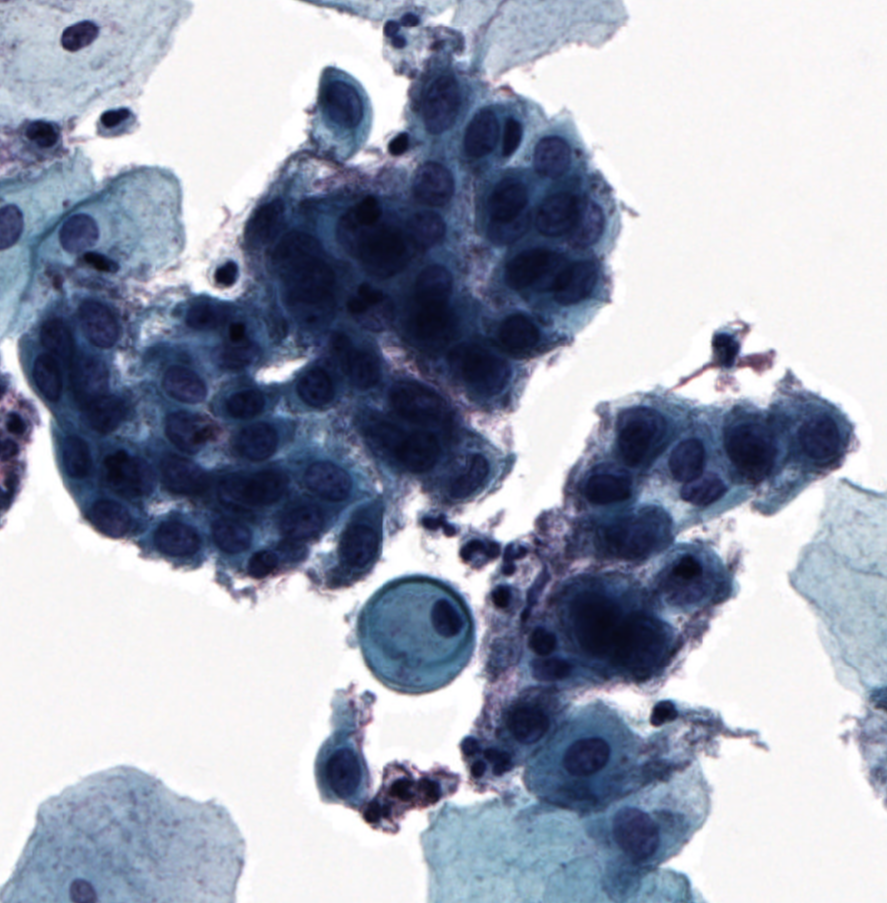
Papanicolaou-stained cervical cytology.
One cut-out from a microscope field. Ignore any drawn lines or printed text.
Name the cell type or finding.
This shows squamous metaplasia.